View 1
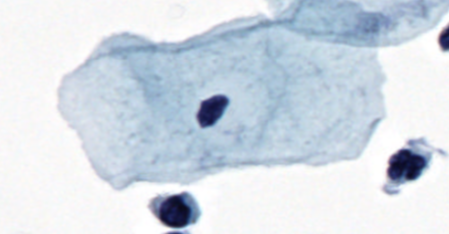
Pap test, light microscopy.
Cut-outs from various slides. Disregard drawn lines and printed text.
Finding: superficial squamous cell(s)
Category: normal cellular component
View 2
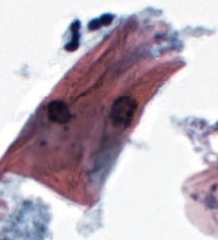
Finding: superficial squamous cell(s)
Category: normal cellular component
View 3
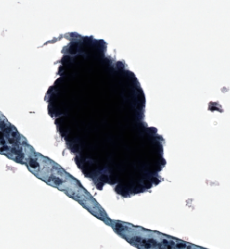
Finding: high-grade squamous intraepithelial lesion (HSIL)
Category: epithelial cell abnormality, squamous
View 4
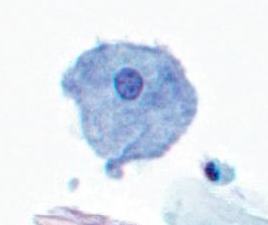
Finding: Gardnerella vaginalis (shift in flora suggestive of bacterial vaginosis)
Category: organism
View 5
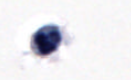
Finding: neutrophil(s)